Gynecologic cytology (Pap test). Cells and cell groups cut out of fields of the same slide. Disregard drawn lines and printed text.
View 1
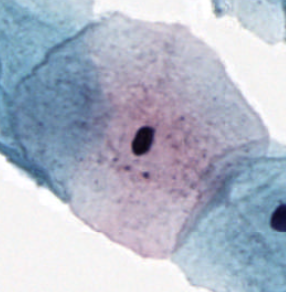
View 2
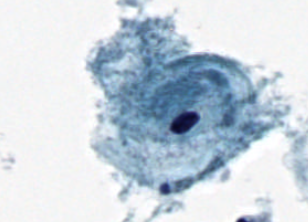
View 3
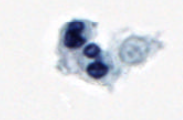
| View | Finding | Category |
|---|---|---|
| 1 | superficial squamous cell(s) | normal cellular component |
| 2 | shift in flora suggestive of bacterial vaginosis | organism |
| 3 | polymorphonuclear neutrophil(s) | - |